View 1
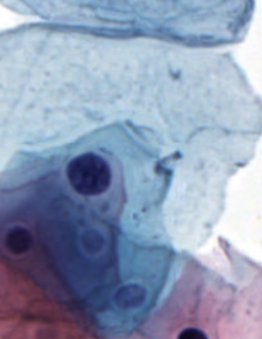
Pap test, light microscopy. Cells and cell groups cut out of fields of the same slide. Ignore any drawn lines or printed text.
Finding: intermediate squamous cell(s)
Category: normal cellular component
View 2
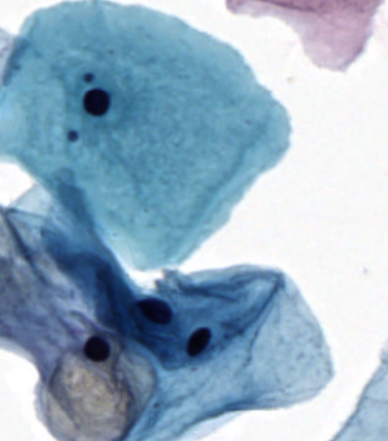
Finding: superficial squamous cell(s)
Category: normal cellular component
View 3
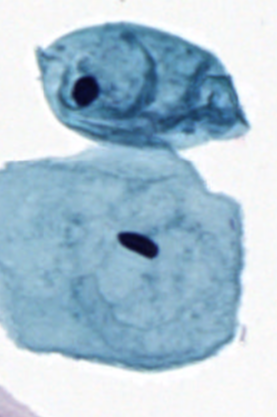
Finding: superficial squamous cell(s)
Category: normal cellular component